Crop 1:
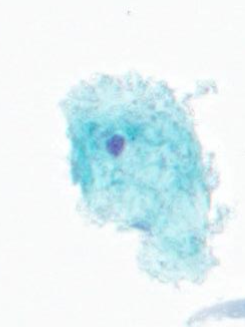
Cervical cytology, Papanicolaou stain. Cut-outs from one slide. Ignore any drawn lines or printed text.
Interpretation: Trichomonas vaginalis.
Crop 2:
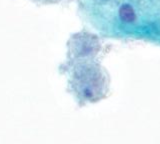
Trichomonas vaginalis. Category: organism.